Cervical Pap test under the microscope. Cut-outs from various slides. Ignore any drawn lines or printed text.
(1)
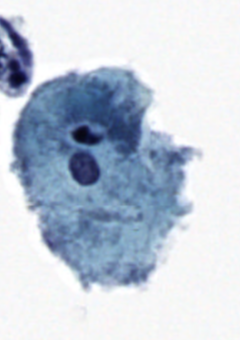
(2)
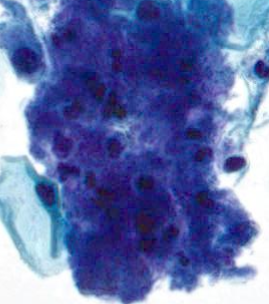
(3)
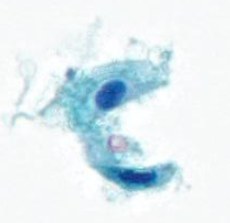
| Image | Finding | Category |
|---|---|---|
| 1 | superficial squamous cell(s) | normal cellular component |
| 2 | Gardnerella vaginalis (shift in flora suggestive of bacterial vaginosis) | organism |
| 3 | squamous metaplasia | non-neoplastic finding |